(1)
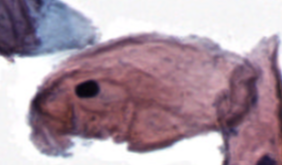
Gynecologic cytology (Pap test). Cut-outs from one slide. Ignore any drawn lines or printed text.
Superficial squamous cell(s). Category: normal cellular component.
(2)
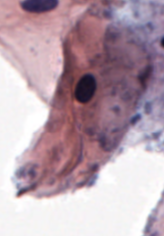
This shows superficial squamous cell(s).
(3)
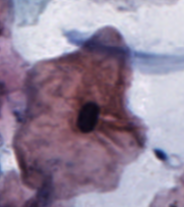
Interpretation: superficial squamous cell(s).